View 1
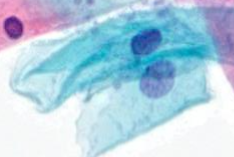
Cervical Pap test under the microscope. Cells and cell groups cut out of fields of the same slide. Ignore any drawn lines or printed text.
Interpretation: intermediate squamous cell(s).
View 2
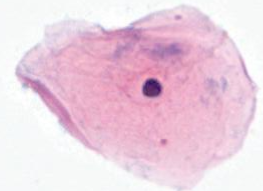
Superficial squamous cell(s). Category: normal cellular component.
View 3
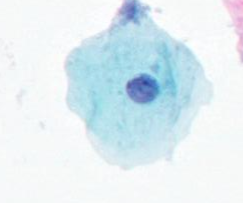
Intermediate squamous cell(s).
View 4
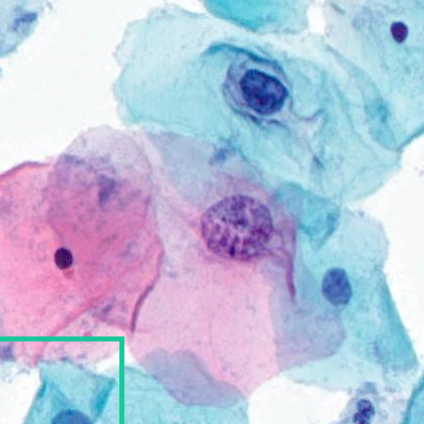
Interpretation: ASC-US.
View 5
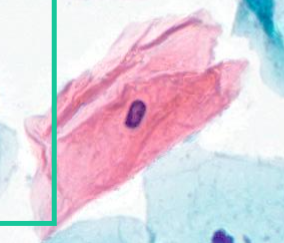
This shows superficial squamous cell(s).
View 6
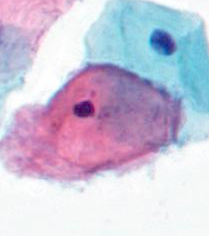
The finding here is superficial squamous cell(s).